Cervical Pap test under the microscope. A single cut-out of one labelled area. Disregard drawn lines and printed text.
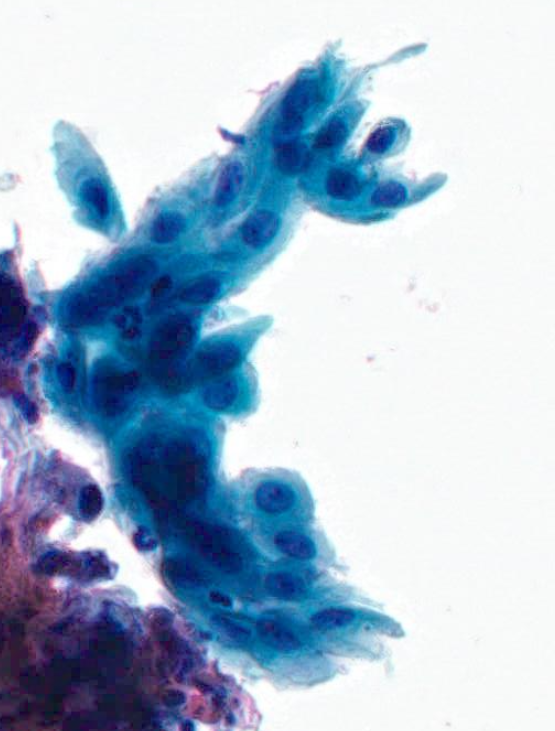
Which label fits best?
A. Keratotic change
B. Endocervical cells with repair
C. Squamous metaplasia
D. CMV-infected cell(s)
C. Squamous metaplasia